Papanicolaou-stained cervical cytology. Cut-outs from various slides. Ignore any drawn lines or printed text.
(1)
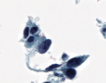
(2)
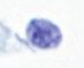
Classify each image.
Image 1: high-grade squamous intraepithelial lesion (HSIL)
Image 2: lymphocyte(s)